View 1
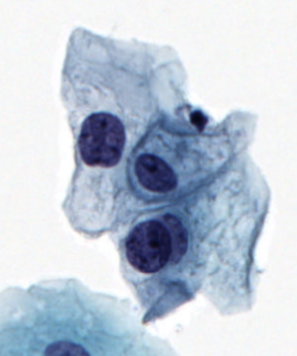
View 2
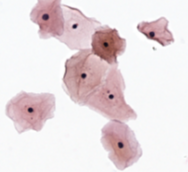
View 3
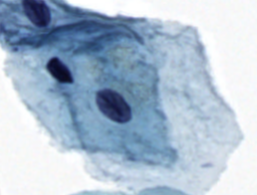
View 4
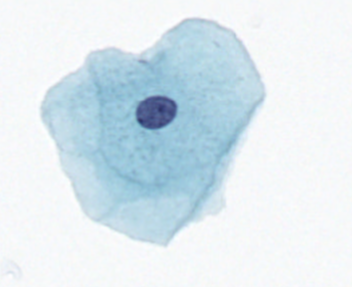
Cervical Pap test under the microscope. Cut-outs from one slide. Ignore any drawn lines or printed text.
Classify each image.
View 1: LSIL
View 2: superficial squamous cell(s)
View 3: intermediate squamous cell(s)
View 4: intermediate squamous cell(s)